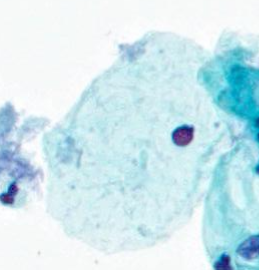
Pap test, light microscopy.
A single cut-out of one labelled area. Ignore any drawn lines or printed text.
This shows superficial squamous cell(s).